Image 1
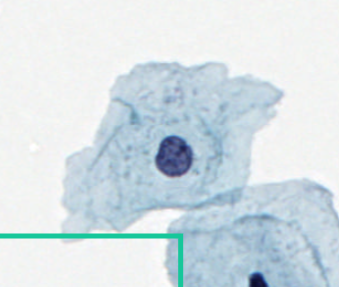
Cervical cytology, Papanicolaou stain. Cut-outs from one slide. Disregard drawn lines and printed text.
Finding: intermediate squamous cell(s)
Category: normal cellular component
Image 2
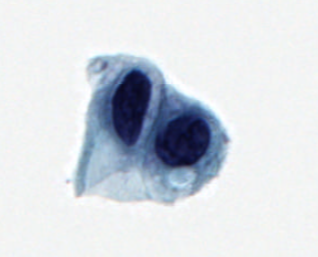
Finding: atypical squamous cells, cannot exclude HSIL (ASC-H)
Category: epithelial cell abnormality, squamous
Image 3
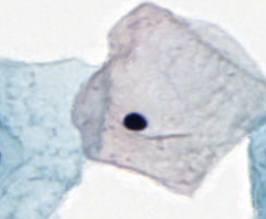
Finding: superficial squamous cell(s)
Category: normal cellular component
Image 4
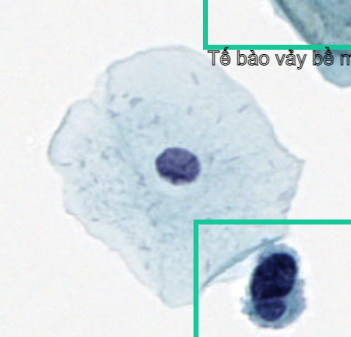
Finding: intermediate squamous cell(s)
Category: normal cellular component